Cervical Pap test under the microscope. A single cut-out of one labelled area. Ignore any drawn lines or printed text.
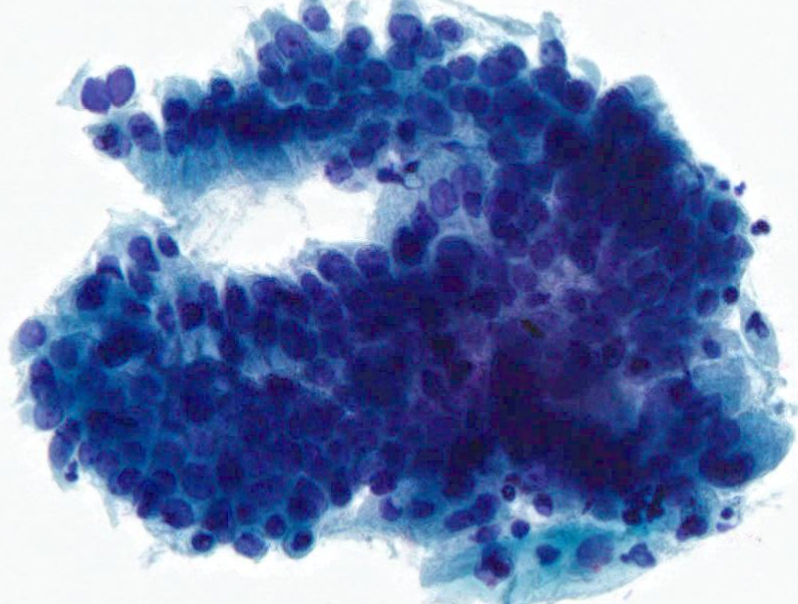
The finding here is adenocarcinoma in situ (AIS).